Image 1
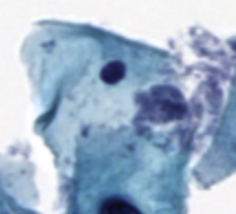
Papanicolaou-stained cervical cytology.
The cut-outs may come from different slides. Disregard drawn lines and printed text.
This shows intermediate squamous cell(s).
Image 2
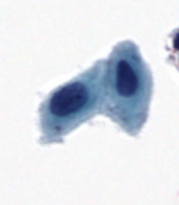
Interpretation: squamous metaplasia.
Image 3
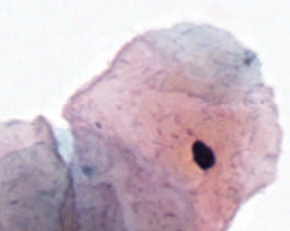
Superficial squamous cell(s).
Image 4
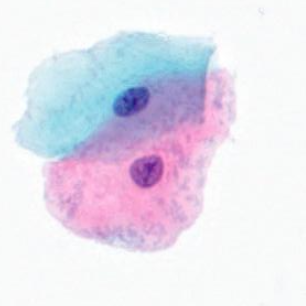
Intermediate squamous cell(s). Category: normal cellular component.
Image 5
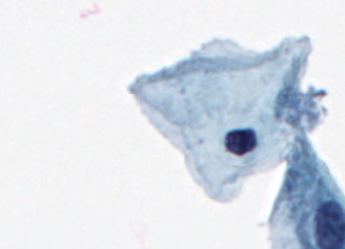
Read as intermediate squamous cell(s).
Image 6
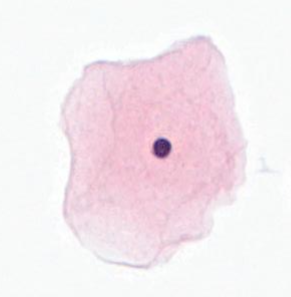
The finding here is superficial squamous cell(s).
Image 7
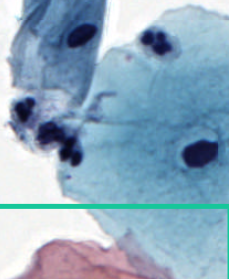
Interpretation: intermediate squamous cell(s).
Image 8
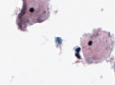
Seen here: Trichomonas vaginalis (category: organism).